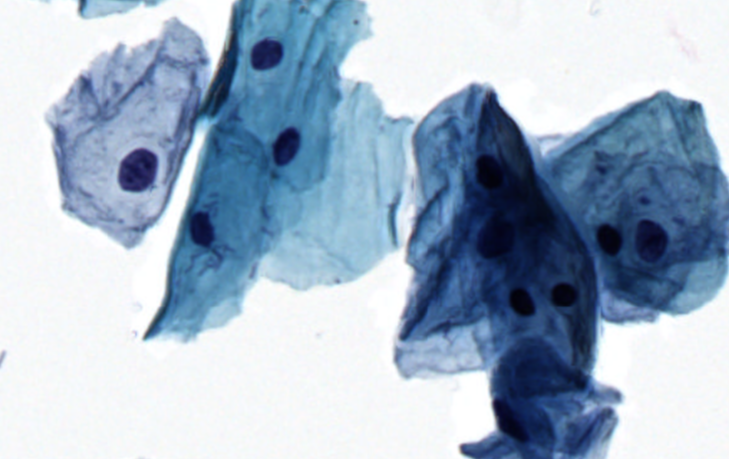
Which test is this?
Gynecologic cytology (Pap test).
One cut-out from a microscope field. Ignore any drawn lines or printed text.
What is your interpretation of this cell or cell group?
The finding here is intermediate squamous cell(s).